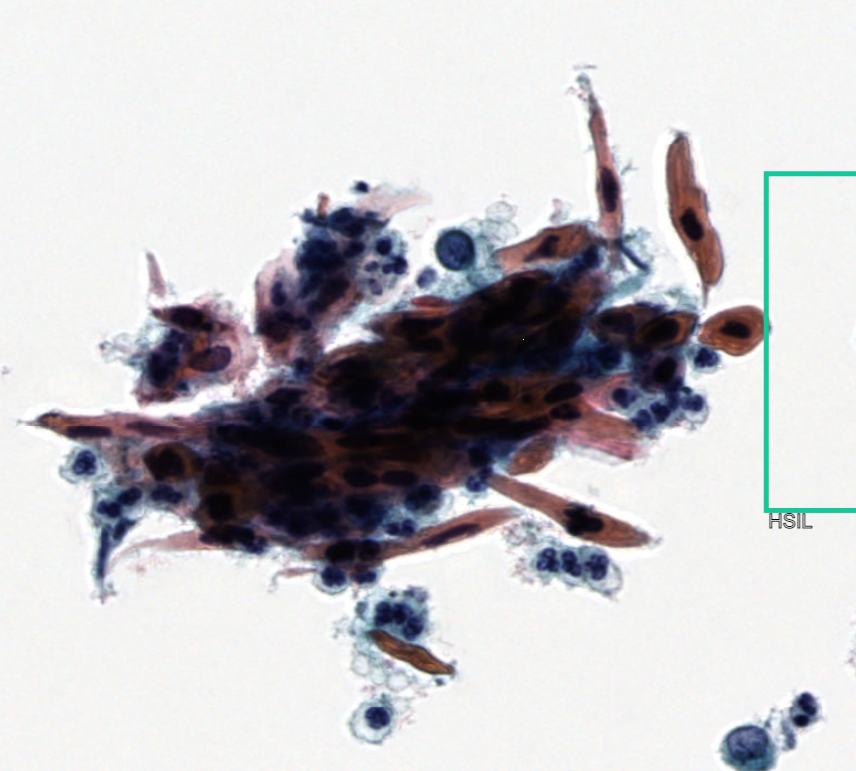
Pap test, light microscopy.
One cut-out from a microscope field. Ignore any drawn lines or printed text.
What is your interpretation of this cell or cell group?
Squamous cell carcinoma (SCC). Category: epithelial cell abnormality, squamous.